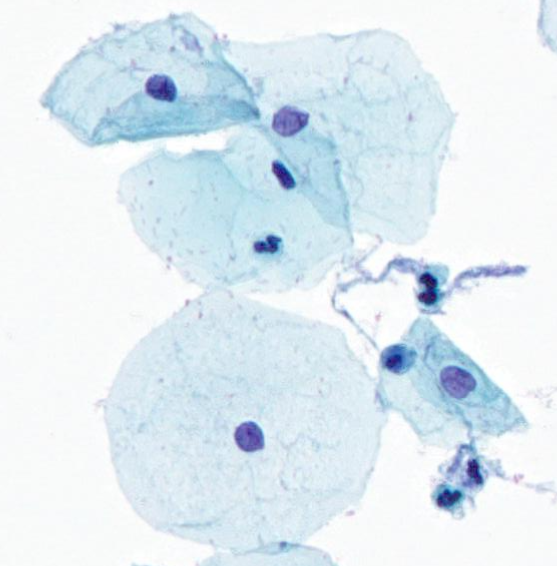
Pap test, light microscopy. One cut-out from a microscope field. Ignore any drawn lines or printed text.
{"finding": "intermediate squamous cell(s)", "category": "normal cellular component"}